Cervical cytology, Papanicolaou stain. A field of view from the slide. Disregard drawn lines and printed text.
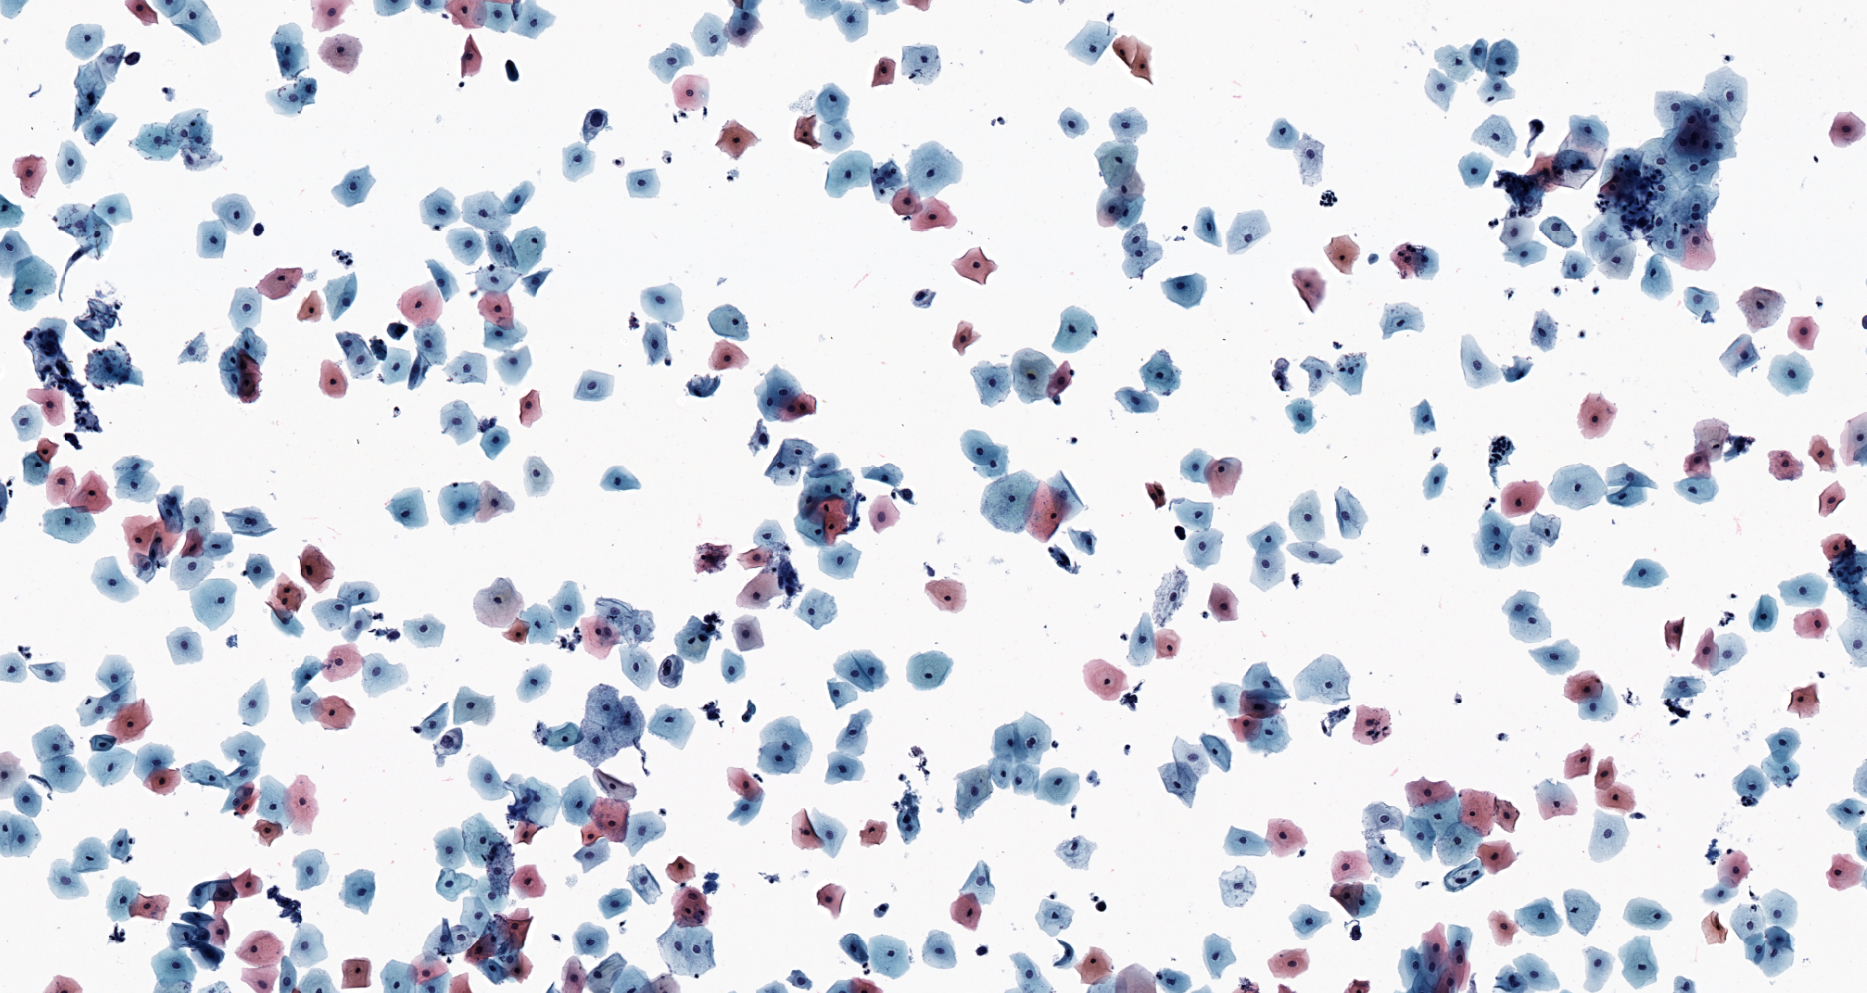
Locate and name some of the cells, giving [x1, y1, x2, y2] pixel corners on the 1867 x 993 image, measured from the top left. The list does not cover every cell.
- [771, 549, 811, 609]: endocervical glandular cell(s)
- [1031, 531, 1091, 588]: endocervical glandular cell(s)